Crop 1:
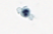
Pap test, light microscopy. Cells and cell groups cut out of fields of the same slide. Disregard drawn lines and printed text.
Finding: polymorphonuclear neutrophil(s)
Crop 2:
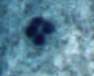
Finding: polymorphonuclear neutrophil(s)
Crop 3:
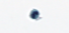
Finding: polymorphonuclear neutrophil(s)